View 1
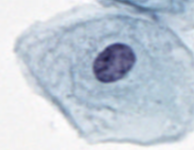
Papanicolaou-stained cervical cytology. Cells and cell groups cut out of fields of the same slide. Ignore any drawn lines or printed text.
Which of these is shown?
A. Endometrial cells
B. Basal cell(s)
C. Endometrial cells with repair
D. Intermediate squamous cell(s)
D. Intermediate squamous cell(s)
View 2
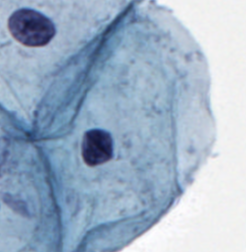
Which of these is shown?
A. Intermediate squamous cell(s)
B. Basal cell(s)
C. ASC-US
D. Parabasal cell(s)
A. Intermediate squamous cell(s)
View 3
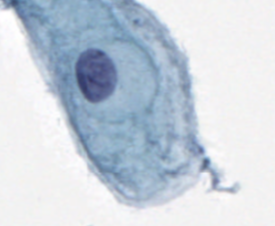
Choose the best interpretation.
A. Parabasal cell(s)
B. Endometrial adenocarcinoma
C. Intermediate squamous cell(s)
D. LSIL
C. Intermediate squamous cell(s)